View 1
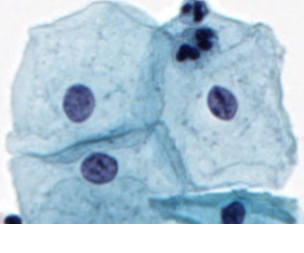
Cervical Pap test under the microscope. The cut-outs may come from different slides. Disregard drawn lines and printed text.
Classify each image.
The finding here is intermediate squamous cell(s).
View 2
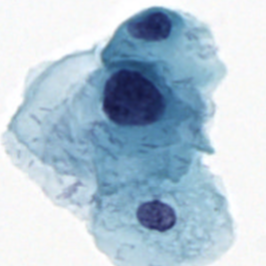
This shows atypical squamous cells of undetermined significance (ASC-US).
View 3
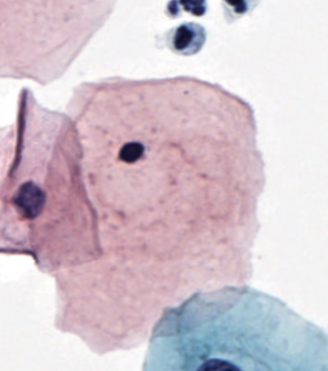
Interpretation: superficial squamous cell(s).
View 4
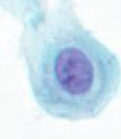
Interpretation: parabasal cell(s).
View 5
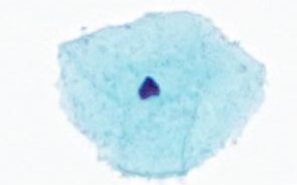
Interpretation: superficial squamous cell(s).